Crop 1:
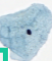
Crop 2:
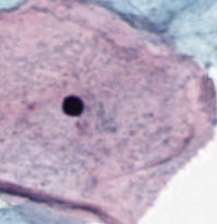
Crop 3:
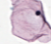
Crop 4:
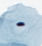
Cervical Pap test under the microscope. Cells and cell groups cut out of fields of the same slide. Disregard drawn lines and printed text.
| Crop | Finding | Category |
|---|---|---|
| 1 | superficial squamous cell(s) | normal cellular component |
| 2 | superficial squamous cell(s) | normal cellular component |
| 3 | superficial squamous cell(s) | normal cellular component |
| 4 | superficial squamous cell(s) | normal cellular component |